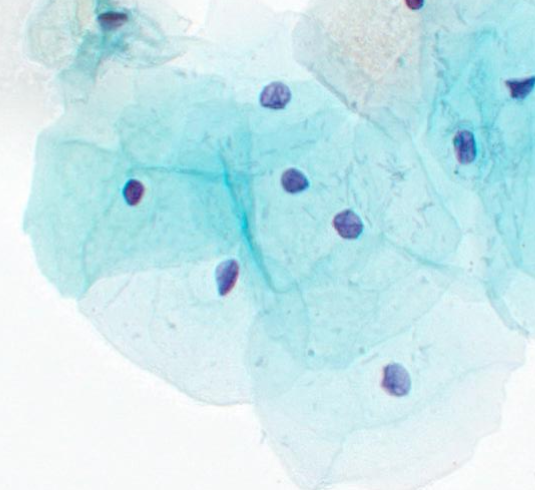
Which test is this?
Pap test, light microscopy.
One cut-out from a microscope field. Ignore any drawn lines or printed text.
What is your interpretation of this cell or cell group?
The finding here is intermediate squamous cell(s).